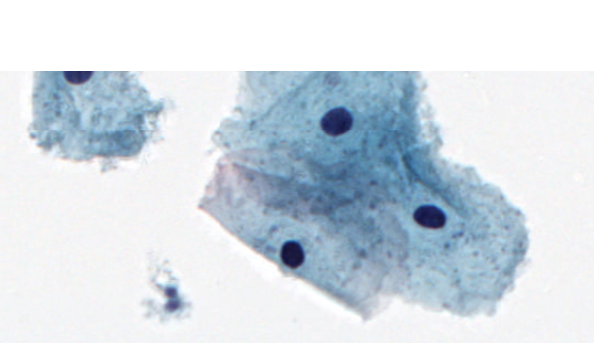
Cervical cytology, Papanicolaou stain.
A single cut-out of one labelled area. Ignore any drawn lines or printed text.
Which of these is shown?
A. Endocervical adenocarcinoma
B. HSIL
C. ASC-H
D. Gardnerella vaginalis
D. Gardnerella vaginalis